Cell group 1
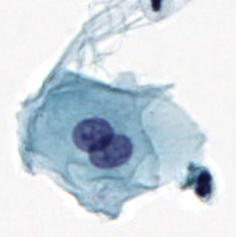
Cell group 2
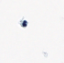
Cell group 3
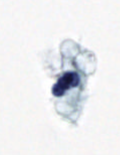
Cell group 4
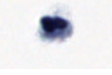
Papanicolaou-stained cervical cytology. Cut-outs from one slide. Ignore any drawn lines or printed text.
Cell group 1: atypical squamous cells of undetermined significance (ASC-US)
Cell group 2: neutrophil(s)
Cell group 3: neutrophil(s)
Cell group 4: neutrophil(s)